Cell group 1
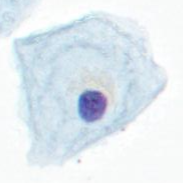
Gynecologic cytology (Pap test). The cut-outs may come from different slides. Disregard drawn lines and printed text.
Finding: intermediate squamous cell(s)
Category: normal cellular component
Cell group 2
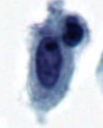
Finding: squamous metaplasia
Category: non-neoplastic finding
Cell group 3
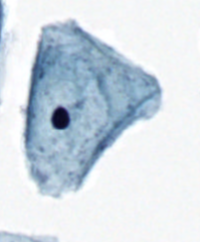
Finding: superficial squamous cell(s)
Category: normal cellular component
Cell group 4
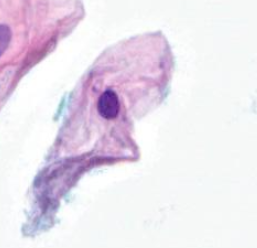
Finding: superficial squamous cell(s)
Category: normal cellular component